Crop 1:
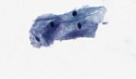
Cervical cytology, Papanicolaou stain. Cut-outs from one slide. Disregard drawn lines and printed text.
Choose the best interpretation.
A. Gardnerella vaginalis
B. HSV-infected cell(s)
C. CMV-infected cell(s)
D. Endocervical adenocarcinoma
A. Gardnerella vaginalis
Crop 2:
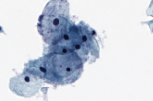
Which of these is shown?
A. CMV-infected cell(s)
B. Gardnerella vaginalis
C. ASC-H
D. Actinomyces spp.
B. Gardnerella vaginalis
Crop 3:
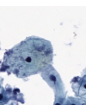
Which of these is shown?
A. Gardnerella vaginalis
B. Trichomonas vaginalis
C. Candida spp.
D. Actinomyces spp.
A. Gardnerella vaginalis